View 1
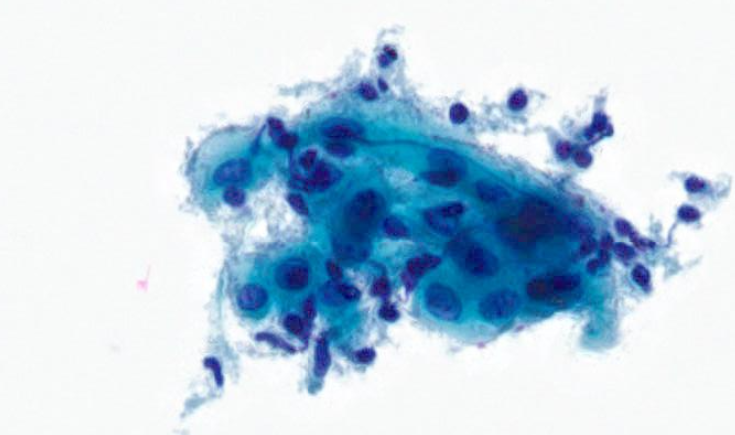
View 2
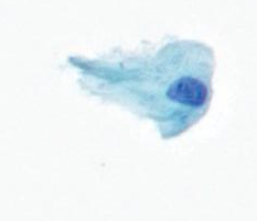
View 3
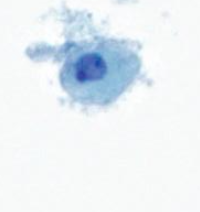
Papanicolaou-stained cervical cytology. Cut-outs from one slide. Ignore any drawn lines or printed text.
{"view_1": "parabasal cell(s)", "view_2": "parabasal cell(s)", "view_3": "parabasal cell(s)"}